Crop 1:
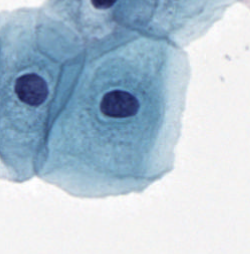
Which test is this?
Papanicolaou-stained cervical cytology.
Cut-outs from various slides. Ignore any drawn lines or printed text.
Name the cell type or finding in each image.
Intermediate squamous cell(s). Category: normal cellular component.
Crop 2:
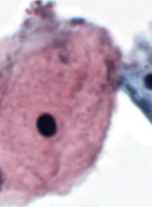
Read as superficial squamous cell(s).
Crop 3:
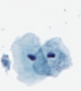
The finding here is superficial squamous cell(s).
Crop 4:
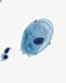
Intermediate squamous cell(s). Category: normal cellular component.
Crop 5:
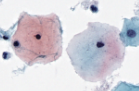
Seen here: superficial squamous cell(s) (category: normal cellular component).